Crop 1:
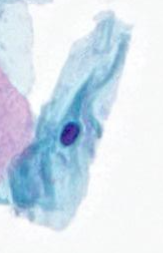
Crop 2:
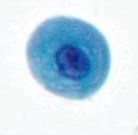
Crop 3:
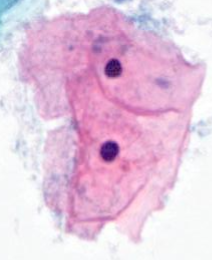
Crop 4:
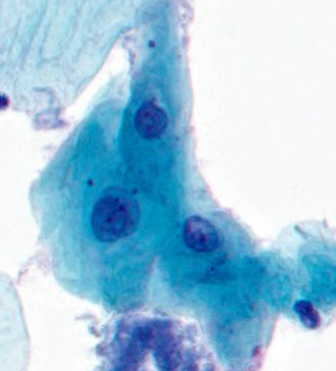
Cervical Pap test under the microscope.
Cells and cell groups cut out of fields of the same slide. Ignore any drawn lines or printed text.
Crop 1: intermediate squamous cell(s)
Crop 2: parabasal cell(s)
Crop 3: superficial squamous cell(s)
Crop 4: squamous metaplasia